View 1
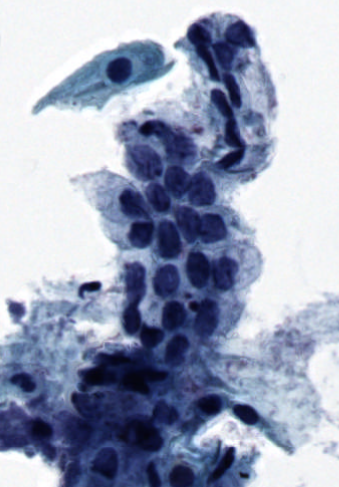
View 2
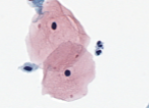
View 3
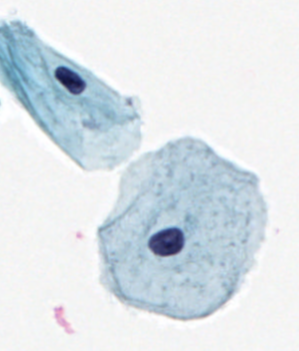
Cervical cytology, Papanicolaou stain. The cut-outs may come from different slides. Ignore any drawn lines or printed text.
{"view_1": "endocervical cell(s)", "view_2": "superficial squamous cell(s)", "view_3": "intermediate squamous cell(s)"}